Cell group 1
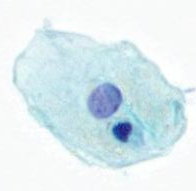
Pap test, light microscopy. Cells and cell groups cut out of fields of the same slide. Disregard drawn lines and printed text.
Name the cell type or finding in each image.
Read as intermediate squamous cell(s).
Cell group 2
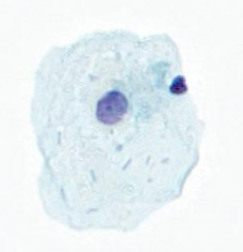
Intermediate squamous cell(s).
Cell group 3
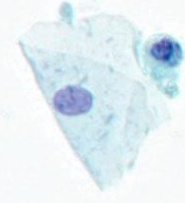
Seen here: intermediate squamous cell(s) (category: normal cellular component).
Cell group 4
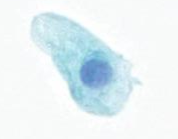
Squamous metaplasia. Category: non-neoplastic finding.